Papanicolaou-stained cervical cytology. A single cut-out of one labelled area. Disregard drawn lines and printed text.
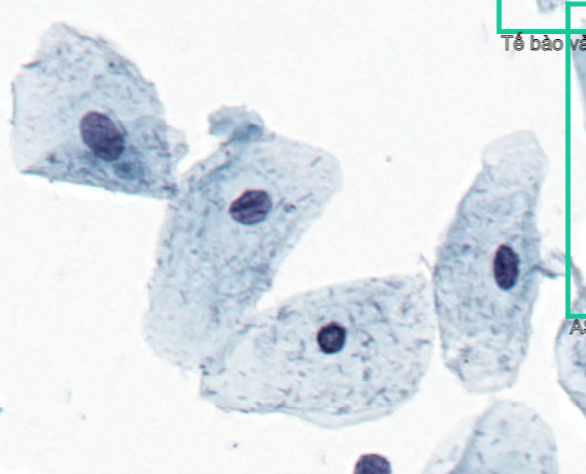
Finding: intermediate squamous cell(s)
Category: normal cellular component